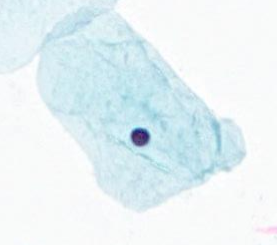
Gynecologic cytology (Pap test).
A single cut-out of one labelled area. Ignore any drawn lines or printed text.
This shows superficial squamous cell(s).